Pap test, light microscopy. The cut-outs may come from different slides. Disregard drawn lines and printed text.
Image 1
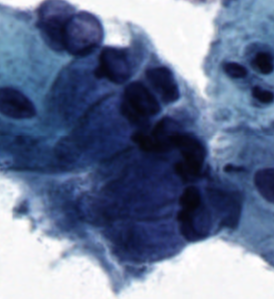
Endocervical cell(s). Category: normal cellular component.
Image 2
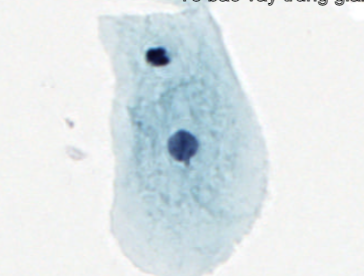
Read as intermediate squamous cell(s).
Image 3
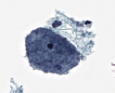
Read as shift in flora suggestive of bacterial vaginosis.